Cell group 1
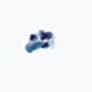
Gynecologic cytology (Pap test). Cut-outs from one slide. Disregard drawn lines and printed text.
Read as polymorphonuclear neutrophil(s).
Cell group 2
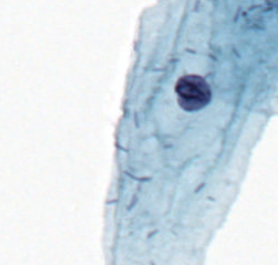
Intermediate squamous cell(s).
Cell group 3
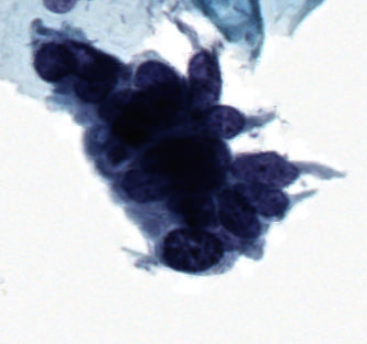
The finding here is adenocarcinoma, NOS.
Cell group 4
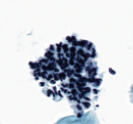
The finding here is polymorphonuclear neutrophil(s).
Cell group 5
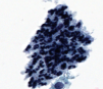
Polymorphonuclear neutrophil(s).
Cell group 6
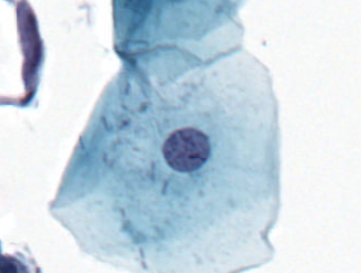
The finding here is intermediate squamous cell(s).